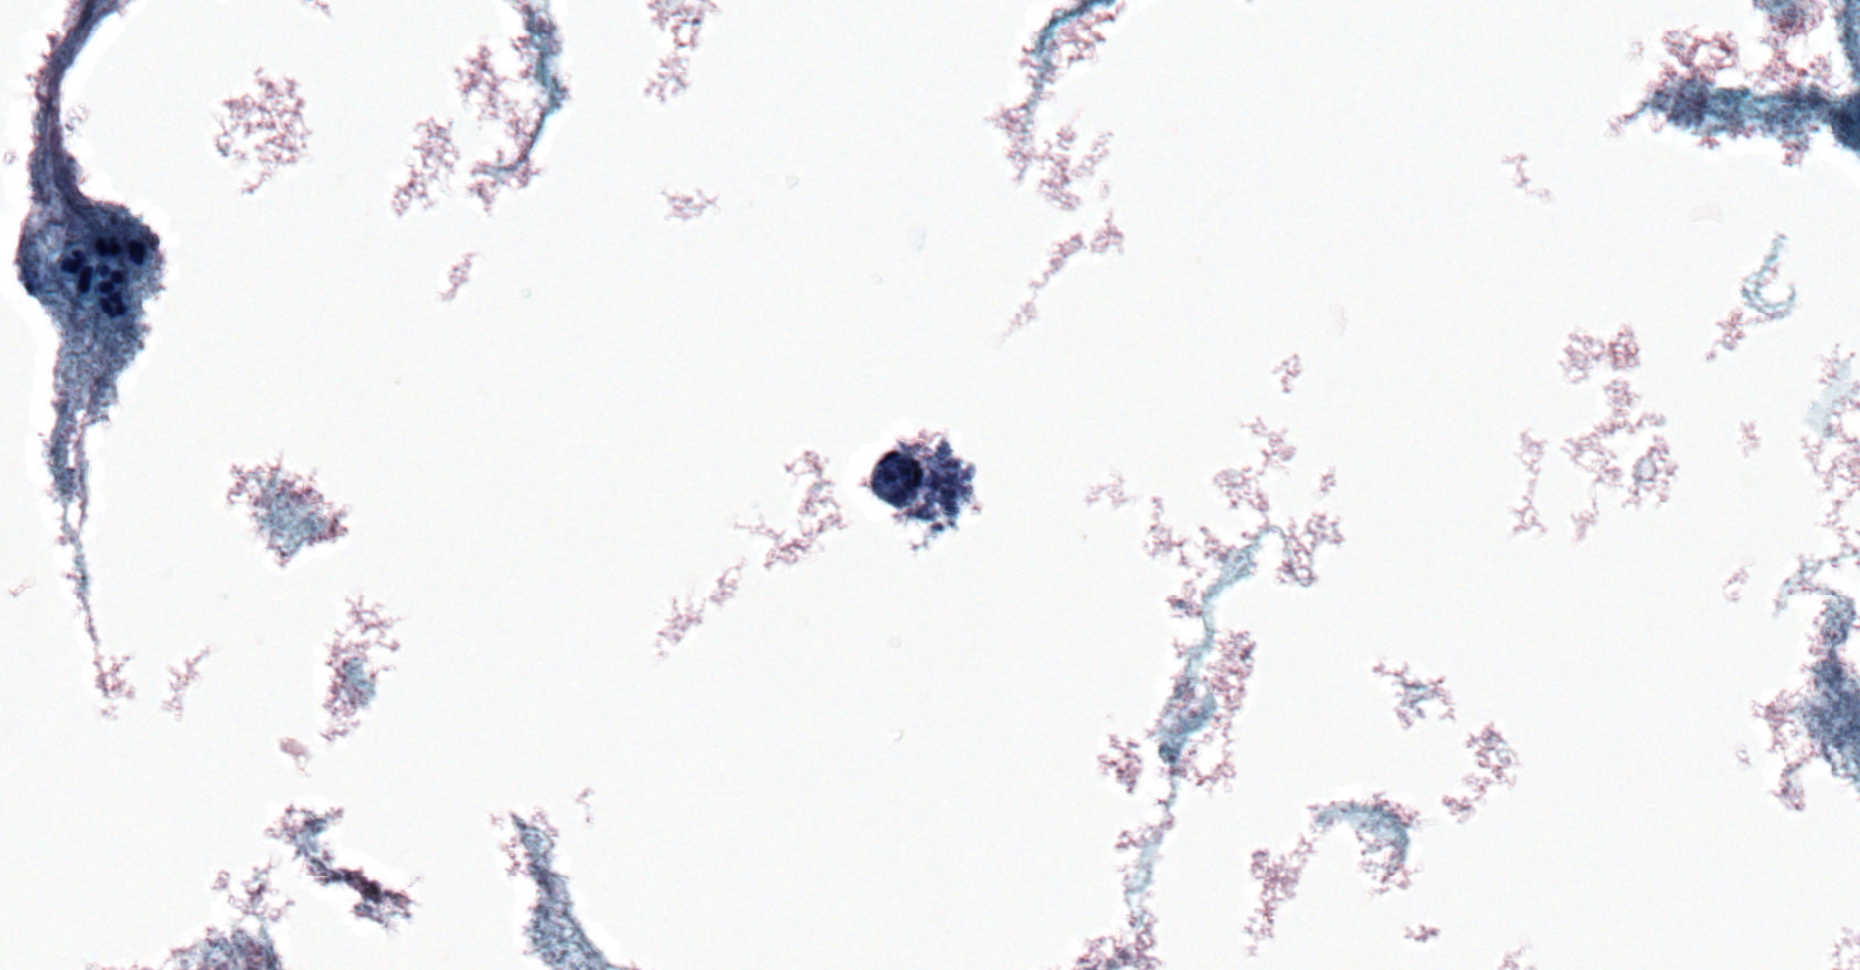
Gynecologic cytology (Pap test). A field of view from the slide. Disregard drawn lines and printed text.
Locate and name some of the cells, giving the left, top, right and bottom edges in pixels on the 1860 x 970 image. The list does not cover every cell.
1. Atypical glandular cells, NOS: left=806, top=353, right=1056, bottom=547